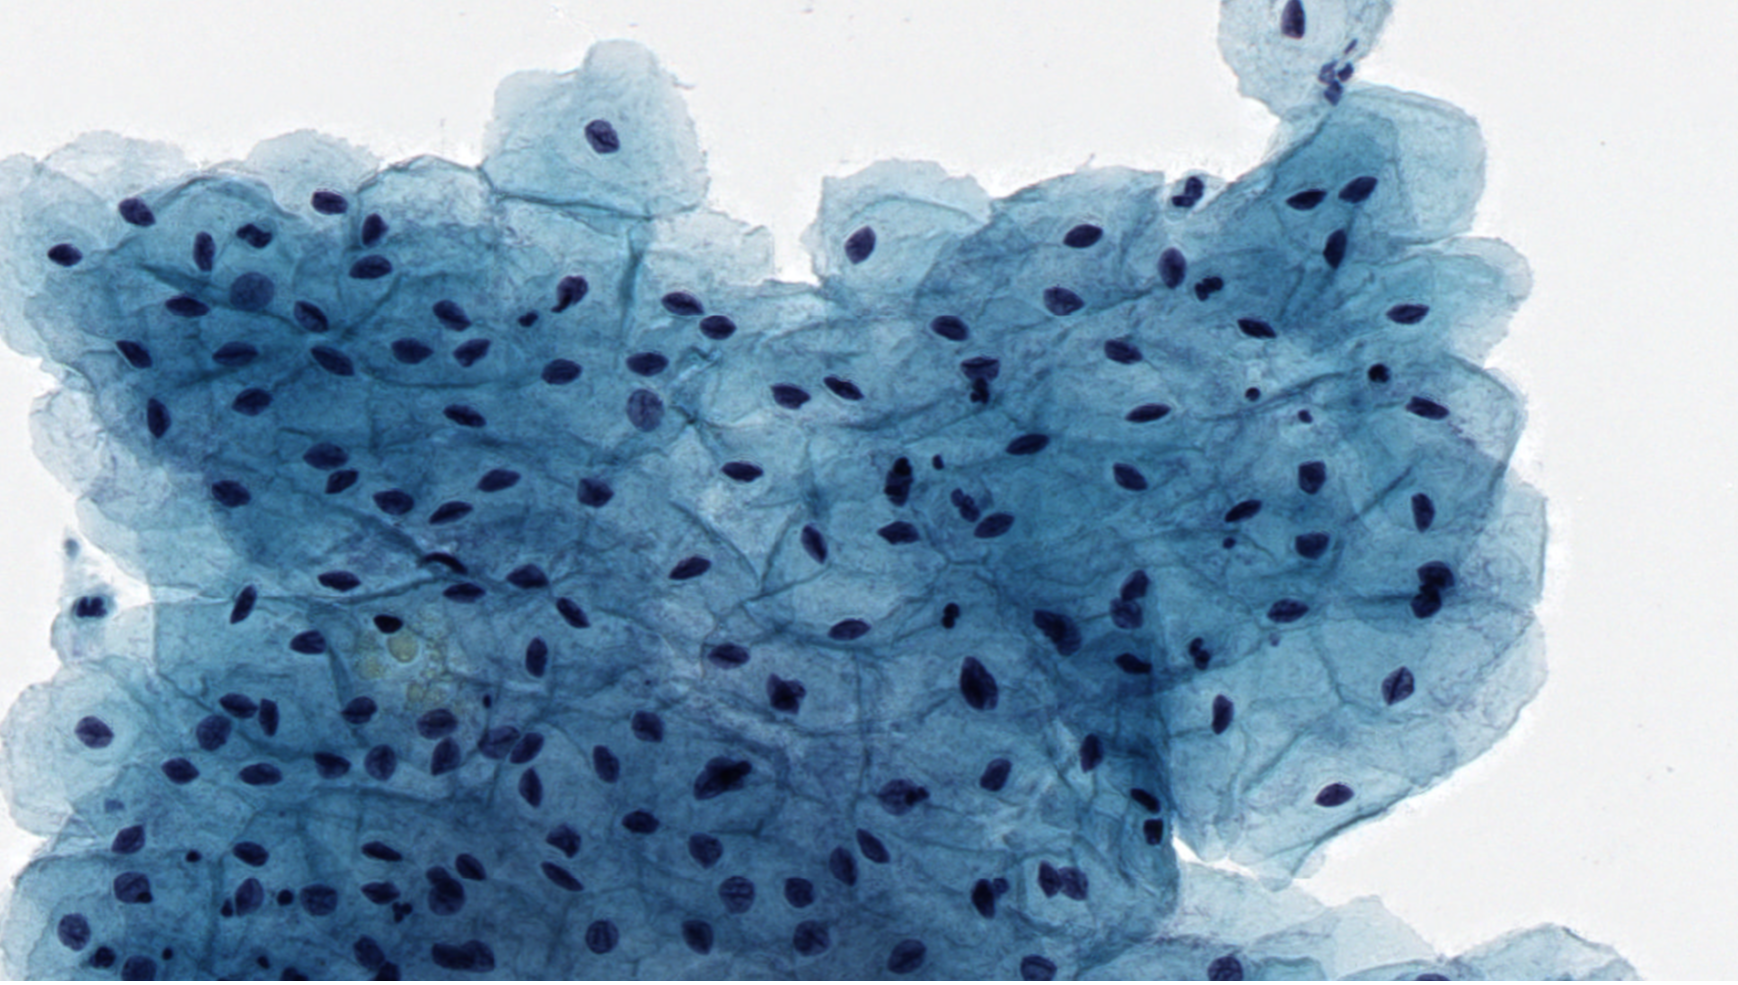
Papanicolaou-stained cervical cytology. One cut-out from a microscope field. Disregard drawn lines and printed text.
Finding: intermediate squamous cell(s)
Category: normal cellular component